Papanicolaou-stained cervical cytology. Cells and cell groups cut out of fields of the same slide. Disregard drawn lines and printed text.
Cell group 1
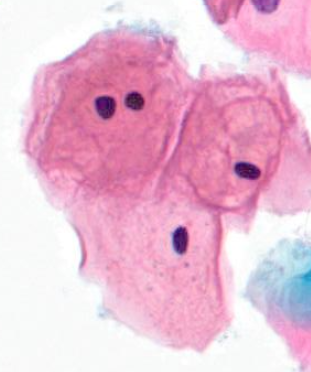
Read as superficial squamous cell(s).
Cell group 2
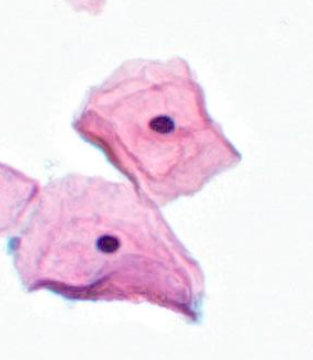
Superficial squamous cell(s).
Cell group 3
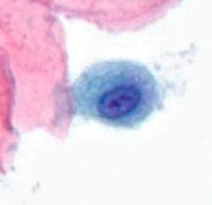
Interpretation: squamous metaplasia.
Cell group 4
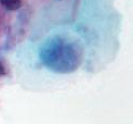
Trichomonas vaginalis. Category: organism.